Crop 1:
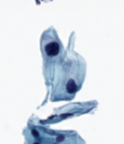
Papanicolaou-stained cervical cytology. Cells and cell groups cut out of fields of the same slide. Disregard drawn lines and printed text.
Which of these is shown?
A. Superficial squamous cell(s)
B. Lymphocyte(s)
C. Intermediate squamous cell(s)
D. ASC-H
D. ASC-H
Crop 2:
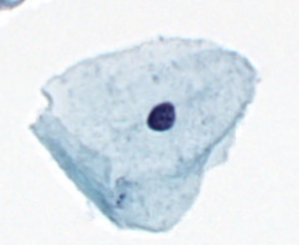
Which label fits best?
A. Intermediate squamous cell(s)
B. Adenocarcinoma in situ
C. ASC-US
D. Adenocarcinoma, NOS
A. Intermediate squamous cell(s)